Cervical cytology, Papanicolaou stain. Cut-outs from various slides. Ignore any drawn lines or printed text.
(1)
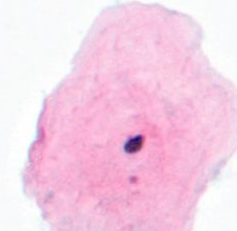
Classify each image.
The finding here is superficial squamous cell(s).
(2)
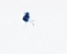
Interpretation: polymorphonuclear neutrophil(s).
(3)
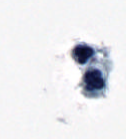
Interpretation: polymorphonuclear neutrophil(s).
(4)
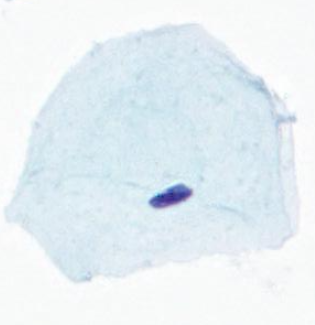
Seen here: superficial squamous cell(s) (category: normal cellular component).